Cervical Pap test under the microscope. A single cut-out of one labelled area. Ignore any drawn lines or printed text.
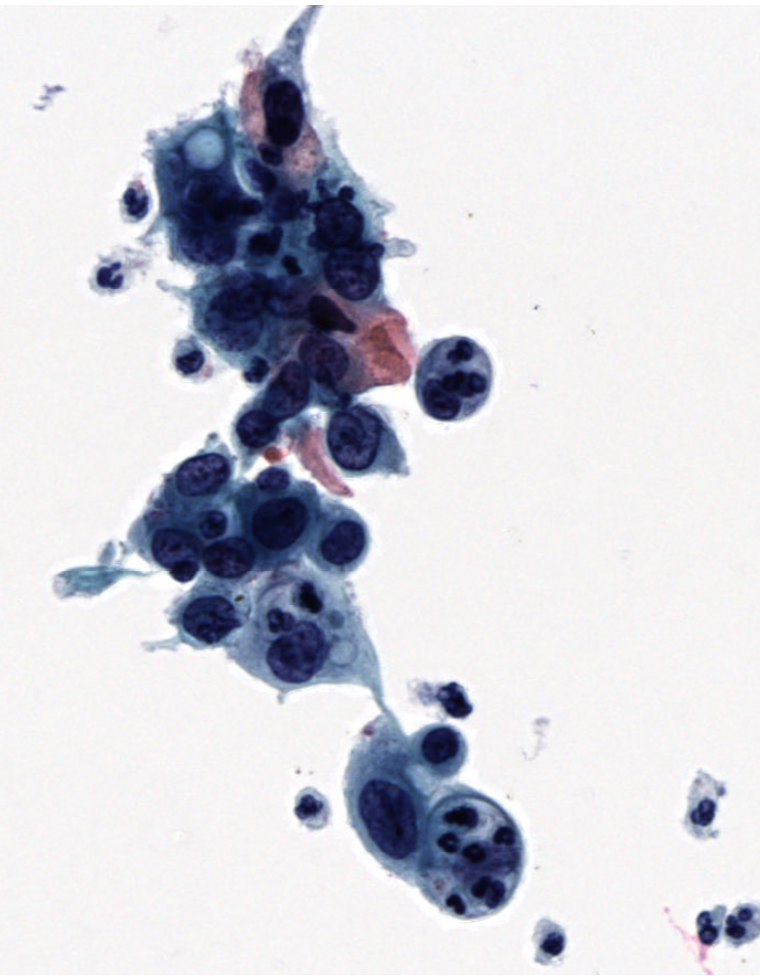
The finding here is high-grade squamous intraepithelial lesion (HSIL).